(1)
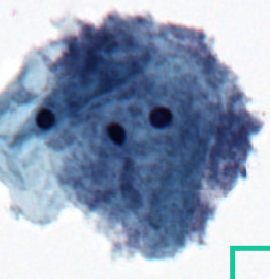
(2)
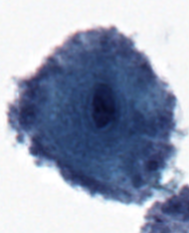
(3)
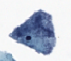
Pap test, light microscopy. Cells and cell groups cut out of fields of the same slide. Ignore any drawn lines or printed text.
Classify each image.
Image 1: shift in flora suggestive of bacterial vaginosis
Image 2: shift in flora suggestive of bacterial vaginosis
Image 3: shift in flora suggestive of bacterial vaginosis